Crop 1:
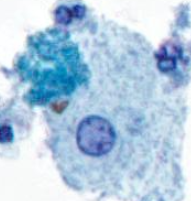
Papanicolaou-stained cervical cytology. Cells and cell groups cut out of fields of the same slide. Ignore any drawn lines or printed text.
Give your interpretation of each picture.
Atypical squamous cells of undetermined significance (ASC-US). Category: epithelial cell abnormality, squamous.
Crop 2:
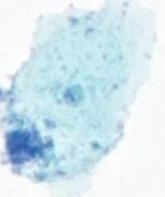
Read as shift in flora suggestive of bacterial vaginosis.
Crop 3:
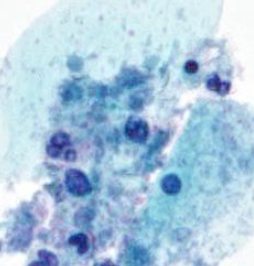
Interpretation: shift in flora suggestive of bacterial vaginosis.
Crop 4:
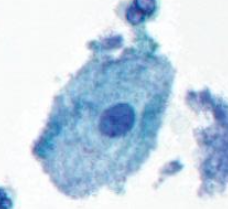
Interpretation: shift in flora suggestive of bacterial vaginosis.
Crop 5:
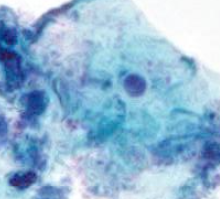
Seen here: shift in flora suggestive of bacterial vaginosis (category: organism).
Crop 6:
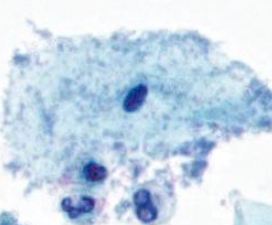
Shift in flora suggestive of bacterial vaginosis. Category: organism.